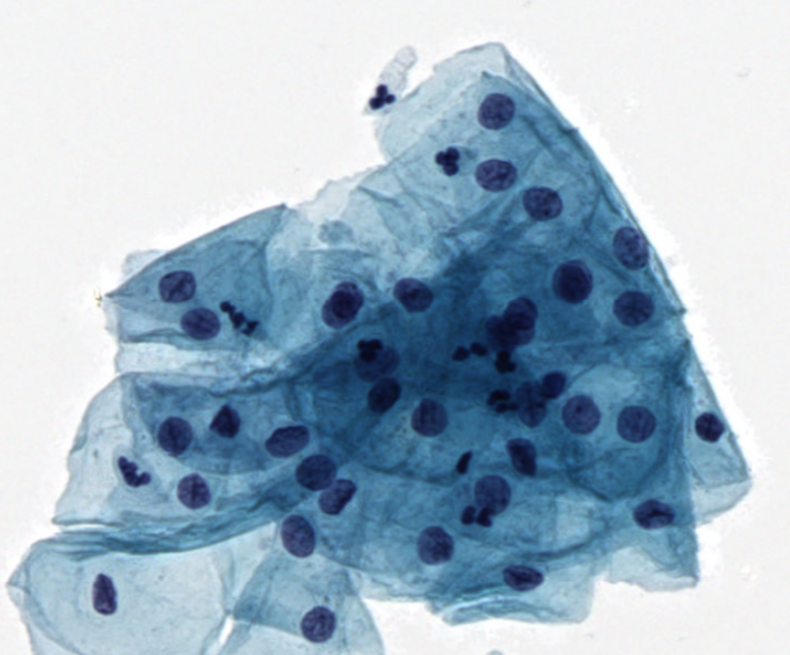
Gynecologic cytology (Pap test).
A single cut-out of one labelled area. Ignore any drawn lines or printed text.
Interpretation: intermediate squamous cell(s).